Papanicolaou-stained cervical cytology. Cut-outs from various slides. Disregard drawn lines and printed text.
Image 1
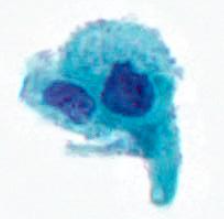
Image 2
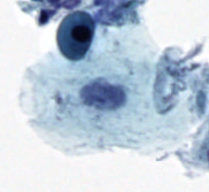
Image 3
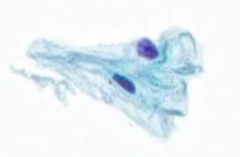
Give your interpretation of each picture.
Image 1: atypical squamous cells, cannot exclude HSIL (ASC-H)
Image 2: intermediate squamous cell(s)
Image 3: intermediate squamous cell(s)